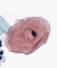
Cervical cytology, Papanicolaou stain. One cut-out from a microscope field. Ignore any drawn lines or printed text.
Seen here: superficial squamous cell(s) (category: normal cellular component).